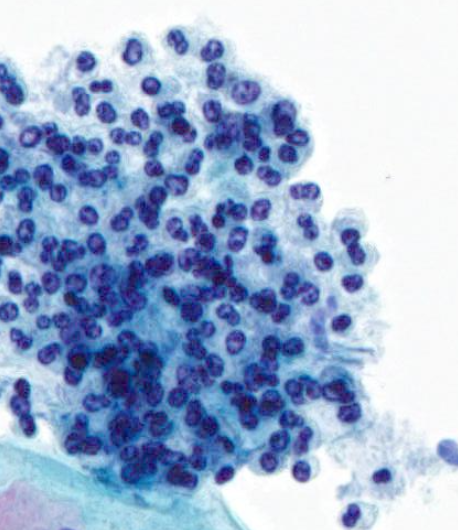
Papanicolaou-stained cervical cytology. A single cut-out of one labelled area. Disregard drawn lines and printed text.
The finding here is polymorphonuclear neutrophil(s).